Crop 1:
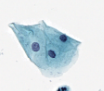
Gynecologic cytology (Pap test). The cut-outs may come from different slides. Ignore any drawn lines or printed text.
Finding: intermediate squamous cell(s)
Category: normal cellular component
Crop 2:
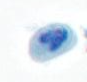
Finding: polymorphonuclear neutrophil(s)
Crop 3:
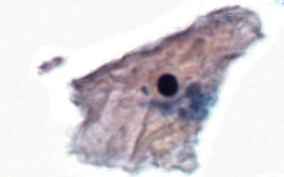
Finding: superficial squamous cell(s)
Category: normal cellular component
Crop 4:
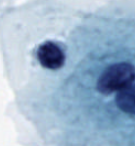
Finding: intermediate squamous cell(s)
Category: normal cellular component
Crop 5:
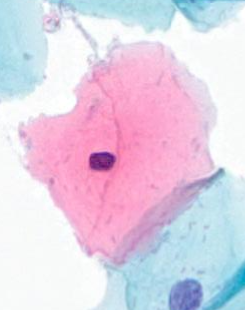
Finding: superficial squamous cell(s)
Category: normal cellular component